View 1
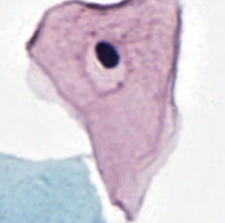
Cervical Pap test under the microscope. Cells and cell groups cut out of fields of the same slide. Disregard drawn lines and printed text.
Interpretation: superficial squamous cell(s).
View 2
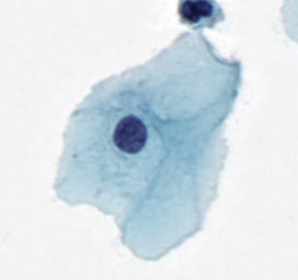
Interpretation: intermediate squamous cell(s).
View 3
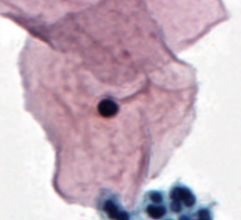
This shows superficial squamous cell(s).
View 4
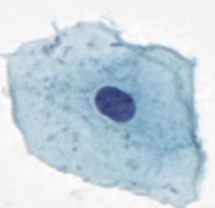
Intermediate squamous cell(s).
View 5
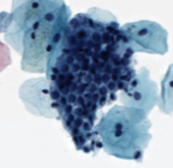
Endocervical glandular cell(s).
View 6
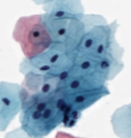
Read as intermediate squamous cell(s).
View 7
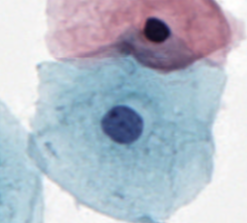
Seen here: intermediate squamous cell(s) (category: normal cellular component).
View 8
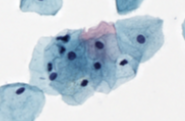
Intermediate squamous cell(s).